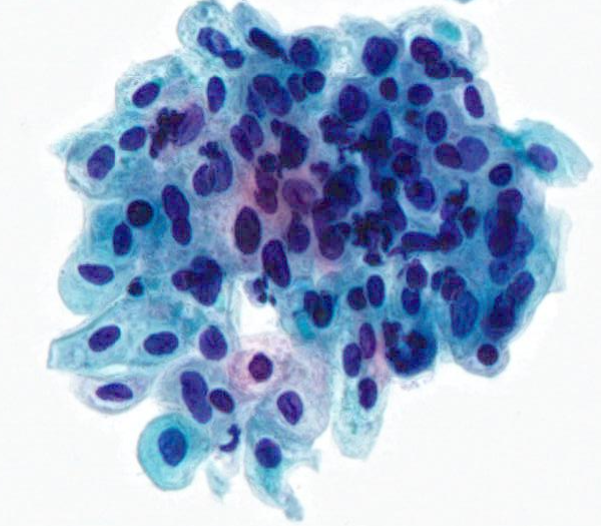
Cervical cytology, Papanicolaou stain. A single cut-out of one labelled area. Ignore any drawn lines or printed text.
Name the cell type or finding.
Read as low-grade squamous intraepithelial lesion (LSIL).